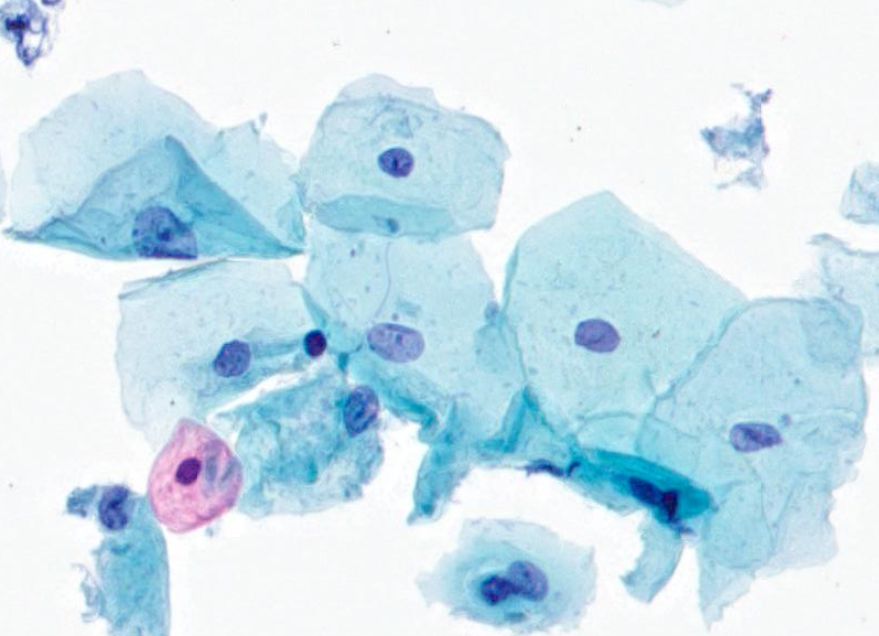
Papanicolaou-stained cervical cytology.
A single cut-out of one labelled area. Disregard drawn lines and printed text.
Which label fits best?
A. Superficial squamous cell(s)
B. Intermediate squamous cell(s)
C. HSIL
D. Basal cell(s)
B. Intermediate squamous cell(s)